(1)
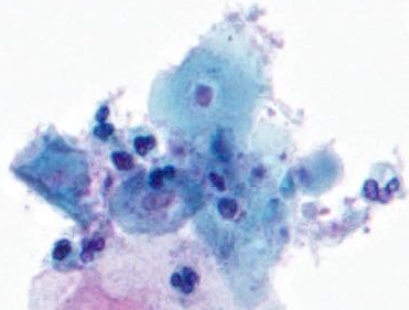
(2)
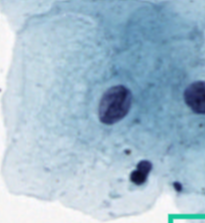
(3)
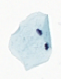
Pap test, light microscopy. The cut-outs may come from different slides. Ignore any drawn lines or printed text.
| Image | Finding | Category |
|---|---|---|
| 1 | Trichomonas vaginalis | organism |
| 2 | intermediate squamous cell(s) | normal cellular component |
| 3 | superficial squamous cell(s) | normal cellular component |